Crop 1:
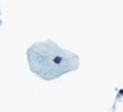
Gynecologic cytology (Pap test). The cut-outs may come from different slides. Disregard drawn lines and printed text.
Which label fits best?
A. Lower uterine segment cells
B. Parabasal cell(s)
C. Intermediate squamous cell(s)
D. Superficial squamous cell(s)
D. Superficial squamous cell(s)
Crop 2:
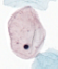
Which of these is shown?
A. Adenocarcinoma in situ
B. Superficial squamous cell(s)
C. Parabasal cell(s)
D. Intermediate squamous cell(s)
B. Superficial squamous cell(s)
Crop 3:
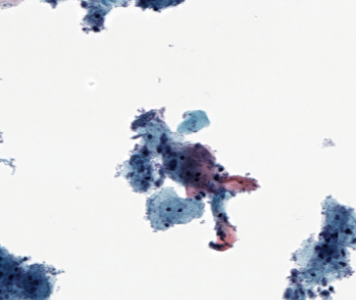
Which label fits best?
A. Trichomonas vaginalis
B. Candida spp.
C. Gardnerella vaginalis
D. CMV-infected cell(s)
C. Gardnerella vaginalis